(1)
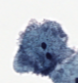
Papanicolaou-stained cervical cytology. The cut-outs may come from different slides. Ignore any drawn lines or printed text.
Read as shift in flora suggestive of bacterial vaginosis.
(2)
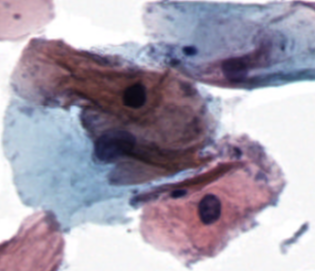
The finding here is superficial squamous cell(s).
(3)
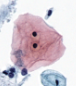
Read as superficial squamous cell(s).
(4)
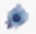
Read as squamous metaplasia.